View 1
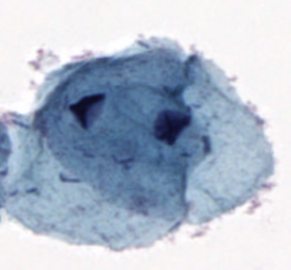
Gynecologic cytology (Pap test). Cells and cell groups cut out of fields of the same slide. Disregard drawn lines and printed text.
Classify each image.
The finding here is intermediate squamous cell(s).
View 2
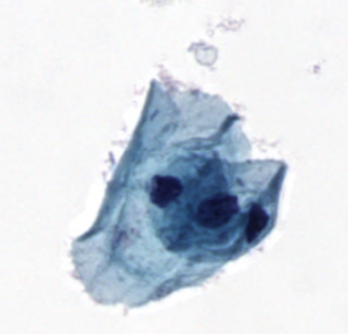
Intermediate squamous cell(s).
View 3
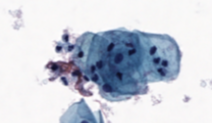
Seen here: intermediate squamous cell(s) (category: normal cellular component).
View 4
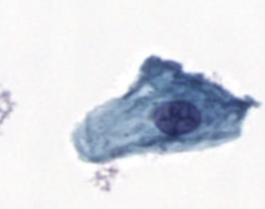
Interpretation: intermediate squamous cell(s).
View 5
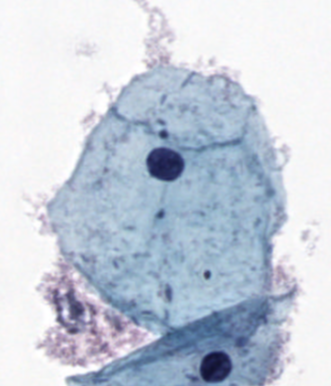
Intermediate squamous cell(s).
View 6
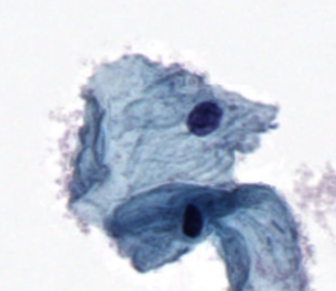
Intermediate squamous cell(s).
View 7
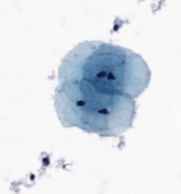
Intermediate squamous cell(s).
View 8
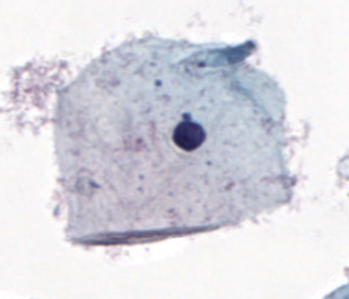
The finding here is intermediate squamous cell(s).